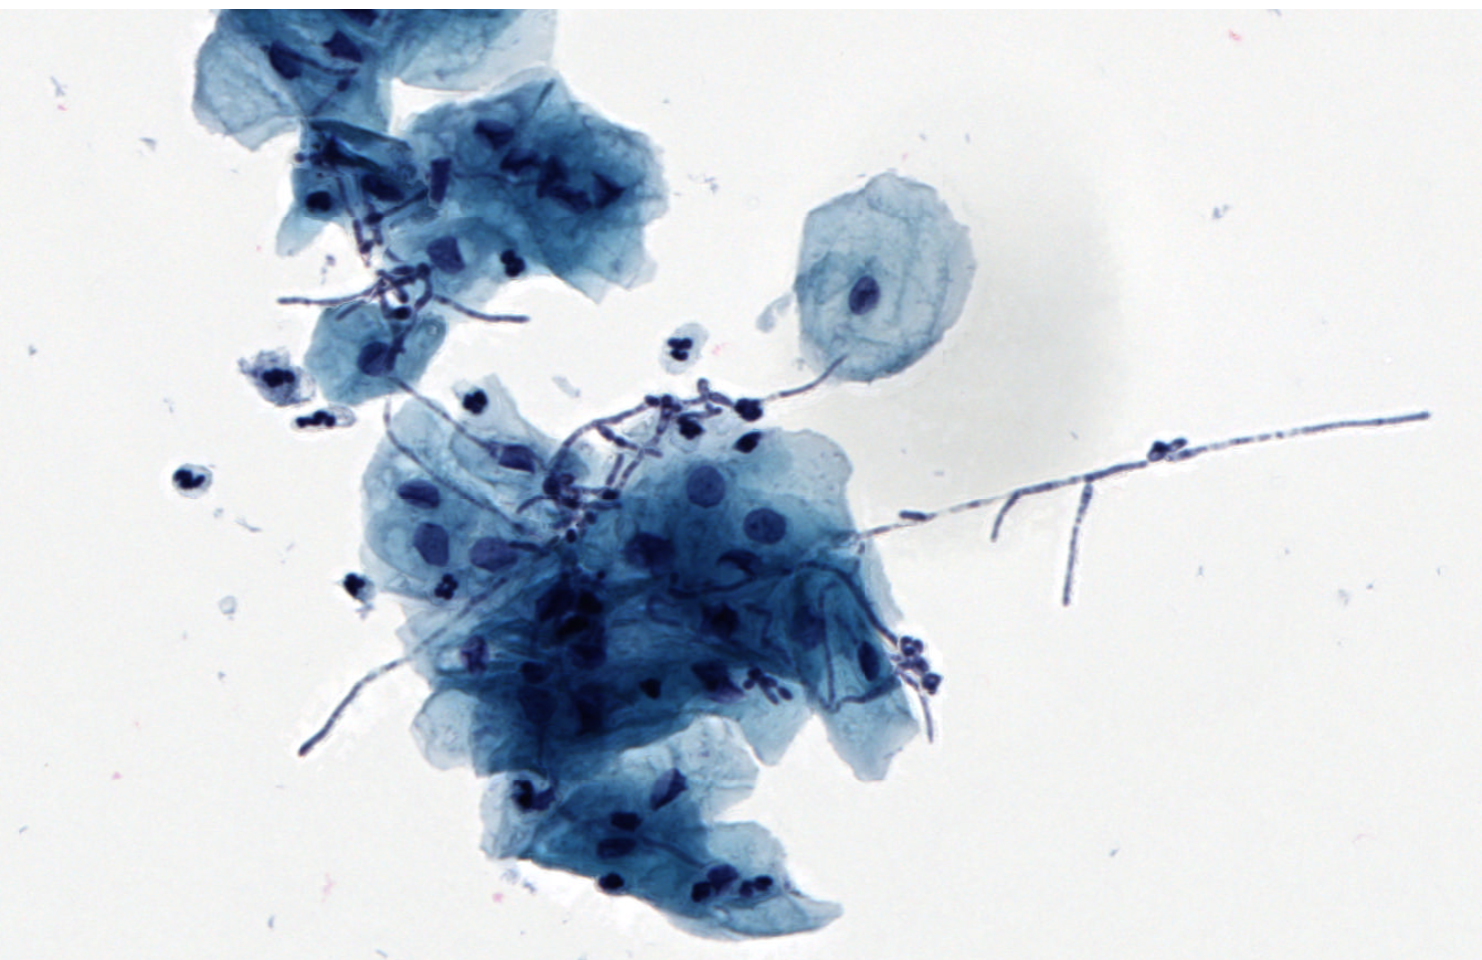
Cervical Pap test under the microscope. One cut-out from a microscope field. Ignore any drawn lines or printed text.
Finding: fungal organisms morphologically consistent with Candida spp.
Category: organism